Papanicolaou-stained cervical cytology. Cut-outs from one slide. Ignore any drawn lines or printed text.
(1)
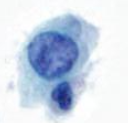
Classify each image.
Seen here: HSIL (category: epithelial cell abnormality, squamous).
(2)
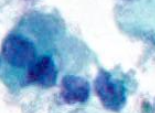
This shows low-grade squamous intraepithelial lesion (LSIL).
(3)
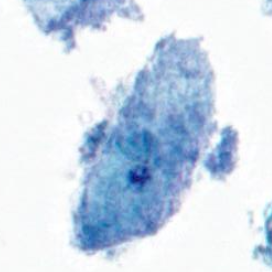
Shift in flora suggestive of bacterial vaginosis.
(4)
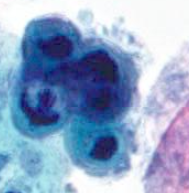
Interpretation: ASC-H.
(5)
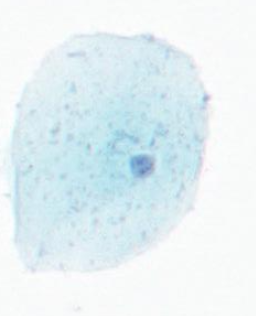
Interpretation: superficial squamous cell(s).